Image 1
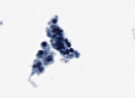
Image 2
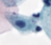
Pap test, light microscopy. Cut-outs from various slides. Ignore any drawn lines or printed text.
{"image_1": "neutrophil(s)", "image_2": "parabasal cell(s)"}